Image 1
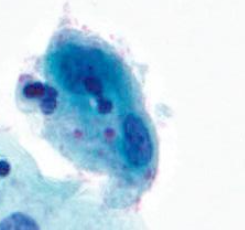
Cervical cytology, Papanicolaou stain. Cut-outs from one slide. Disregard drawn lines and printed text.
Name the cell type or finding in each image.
This shows squamous metaplasia.
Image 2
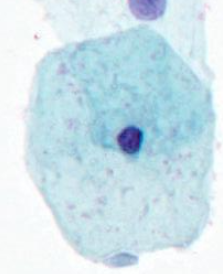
Read as superficial squamous cell(s).
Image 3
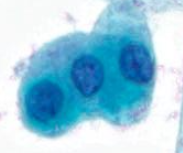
Seen here: squamous metaplasia (category: non-neoplastic finding).
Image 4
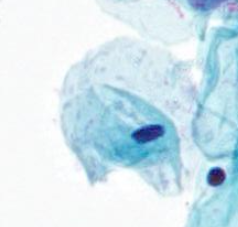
Interpretation: superficial squamous cell(s).
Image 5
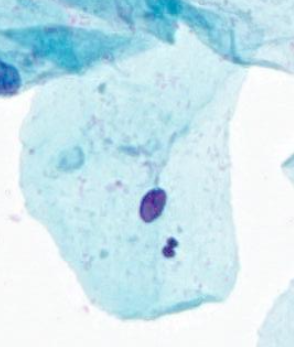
Superficial squamous cell(s).